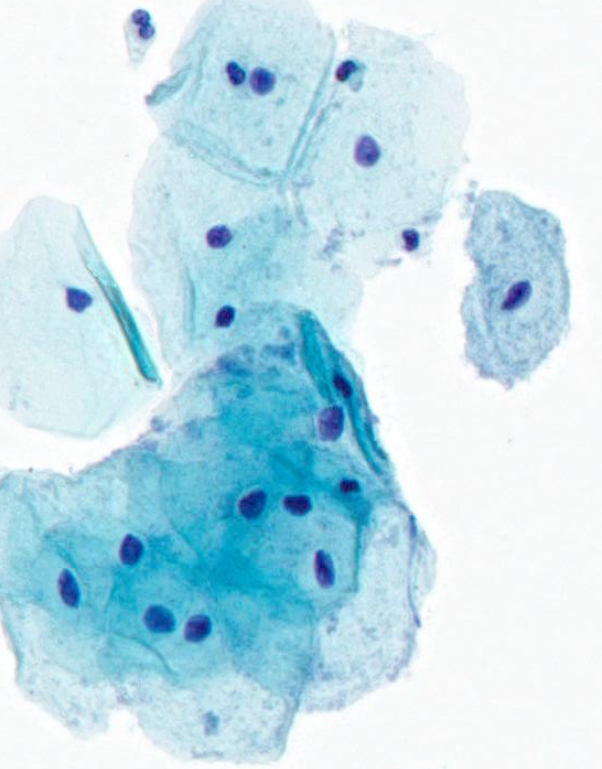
Papanicolaou-stained cervical cytology.
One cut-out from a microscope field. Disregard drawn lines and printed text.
Interpretation: superficial squamous cell(s).